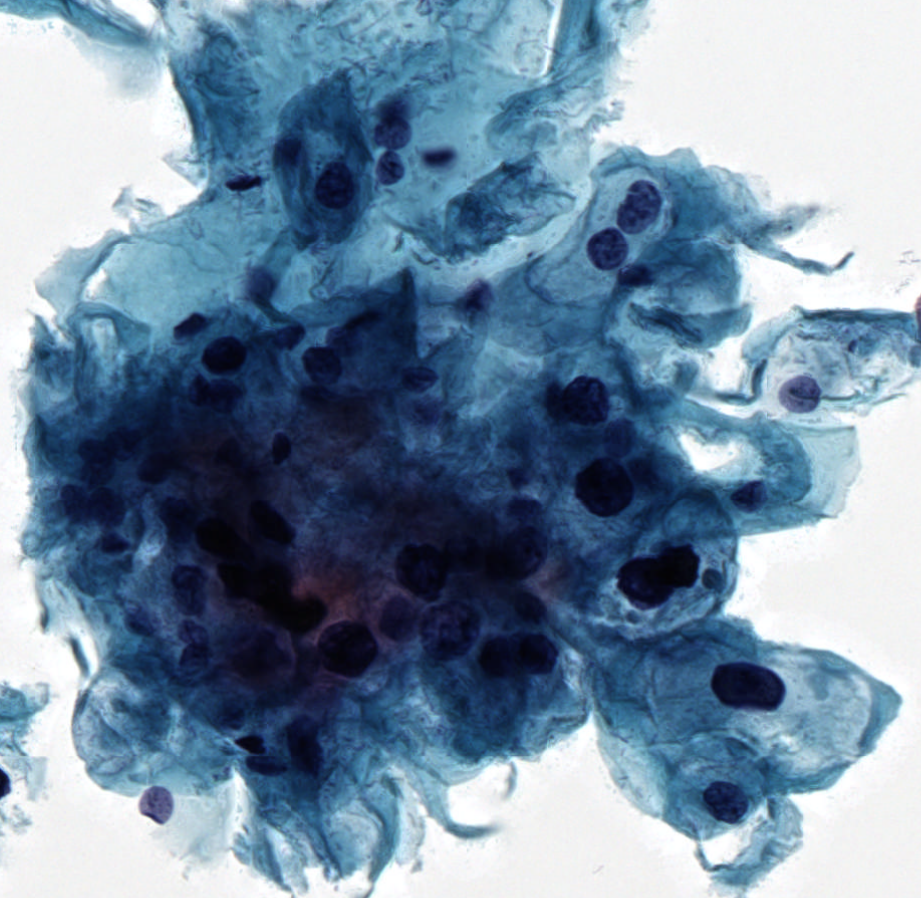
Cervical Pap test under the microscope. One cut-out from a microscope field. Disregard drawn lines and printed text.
{"finding": "LSIL", "category": "epithelial cell abnormality, squamous"}